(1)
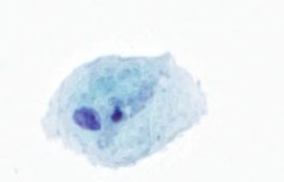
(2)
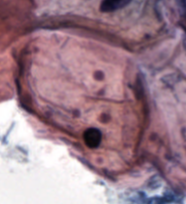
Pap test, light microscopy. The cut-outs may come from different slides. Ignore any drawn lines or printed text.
{"image_1": "intermediate squamous cell(s)", "image_2": "superficial squamous cell(s)"}